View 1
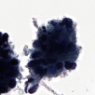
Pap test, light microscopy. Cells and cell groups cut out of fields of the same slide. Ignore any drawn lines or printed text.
Finding: HSIL
Category: epithelial cell abnormality, squamous
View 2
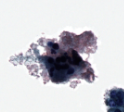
Finding: HSIL
Category: epithelial cell abnormality, squamous
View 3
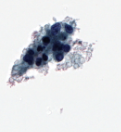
Finding: HSIL
Category: epithelial cell abnormality, squamous
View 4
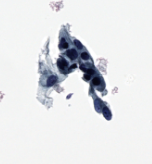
Finding: HSIL
Category: epithelial cell abnormality, squamous